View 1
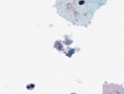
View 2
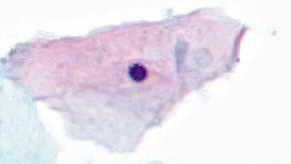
Cervical cytology, Papanicolaou stain.
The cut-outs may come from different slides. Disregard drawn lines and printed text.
View 1: Trichomonas vaginalis
View 2: superficial squamous cell(s)